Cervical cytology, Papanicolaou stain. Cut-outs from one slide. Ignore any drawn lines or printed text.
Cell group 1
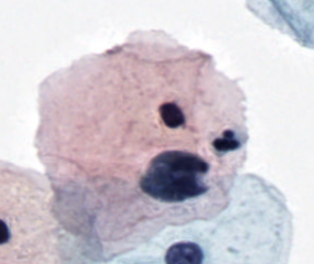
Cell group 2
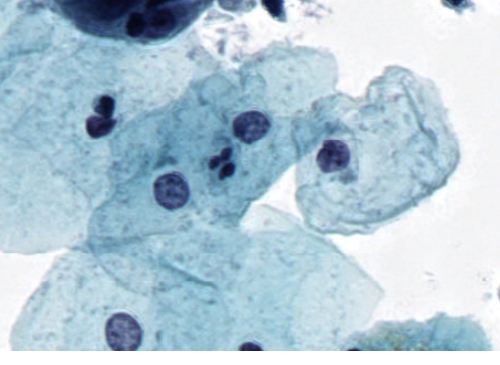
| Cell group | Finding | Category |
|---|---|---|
| 1 | superficial squamous cell(s) | normal cellular component |
| 2 | intermediate squamous cell(s) | normal cellular component |